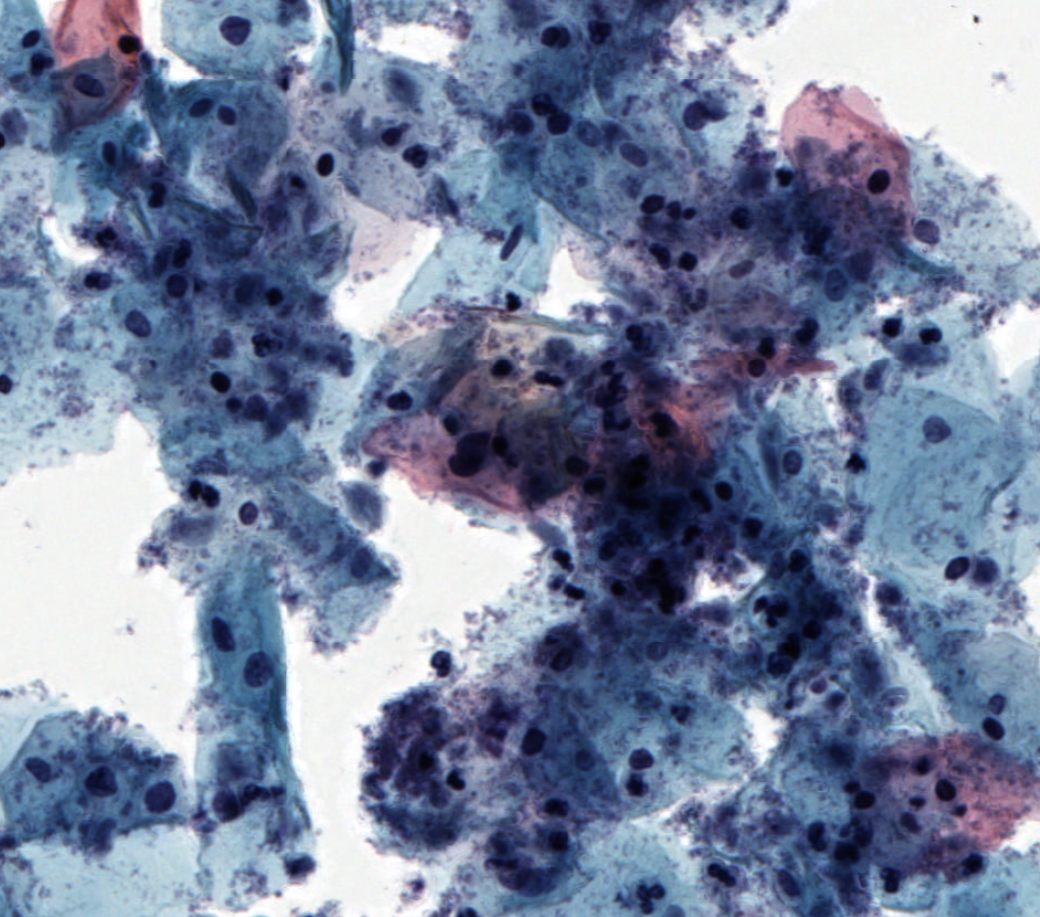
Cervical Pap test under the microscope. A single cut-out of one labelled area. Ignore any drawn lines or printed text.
This shows Gardnerella vaginalis (shift in flora suggestive of bacterial vaginosis).